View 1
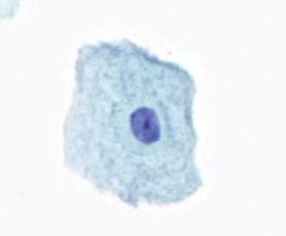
Cervical cytology, Papanicolaou stain.
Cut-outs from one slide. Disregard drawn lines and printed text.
This shows ASC-US.
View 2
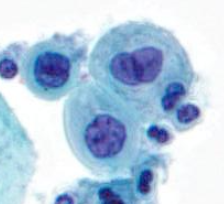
Read as ASC-H.
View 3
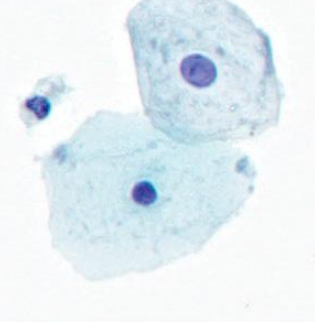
Intermediate squamous cell(s). Category: normal cellular component.
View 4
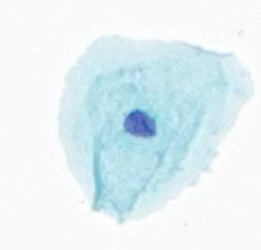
ASC-US. Category: epithelial cell abnormality, squamous.
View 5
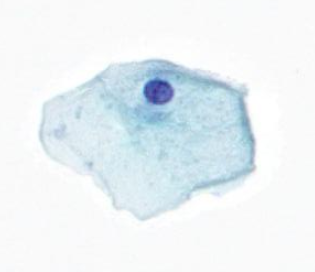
Interpretation: intermediate squamous cell(s).